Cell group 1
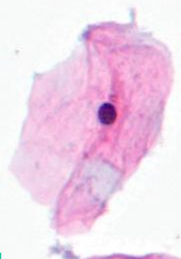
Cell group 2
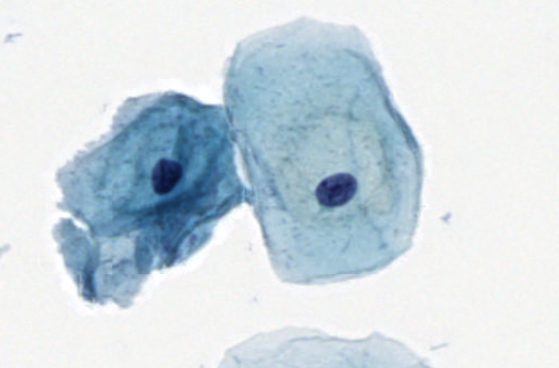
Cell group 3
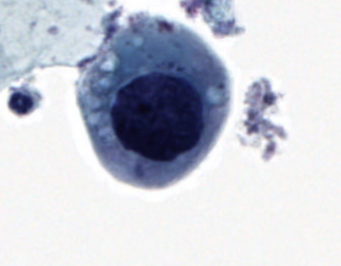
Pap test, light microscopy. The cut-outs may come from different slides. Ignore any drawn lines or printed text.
Cell group 1: superficial squamous cell(s)
Cell group 2: intermediate squamous cell(s)
Cell group 3: high-grade squamous intraepithelial lesion (HSIL)